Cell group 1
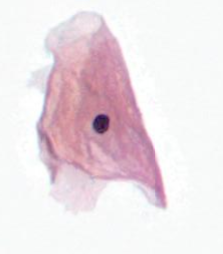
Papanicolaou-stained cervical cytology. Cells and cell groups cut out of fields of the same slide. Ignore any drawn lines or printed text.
Finding: superficial squamous cell(s)
Category: normal cellular component
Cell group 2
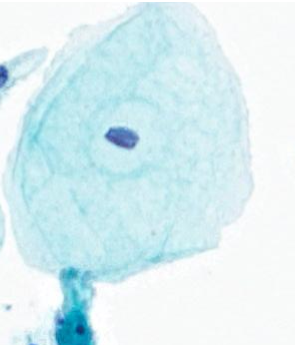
Finding: intermediate squamous cell(s)
Category: normal cellular component
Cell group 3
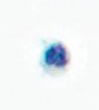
Finding: polymorphonuclear neutrophil(s)